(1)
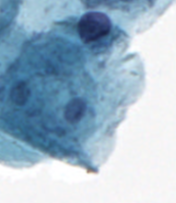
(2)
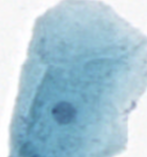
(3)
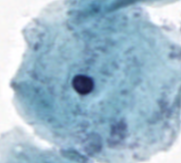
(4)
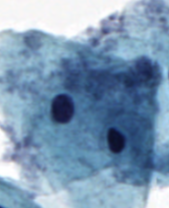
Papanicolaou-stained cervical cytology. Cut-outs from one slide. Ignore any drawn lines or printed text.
Image 1: intermediate squamous cell(s)
Image 2: superficial squamous cell(s)
Image 3: superficial squamous cell(s)
Image 4: superficial squamous cell(s)